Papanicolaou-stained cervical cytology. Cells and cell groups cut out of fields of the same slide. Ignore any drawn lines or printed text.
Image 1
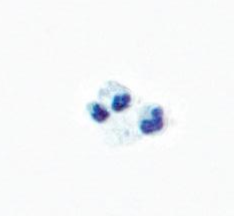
The finding here is polymorphonuclear neutrophil(s).
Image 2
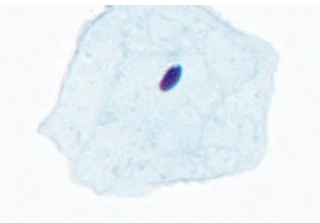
Interpretation: superficial squamous cell(s).
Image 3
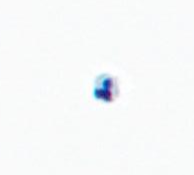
The finding here is polymorphonuclear neutrophil(s).
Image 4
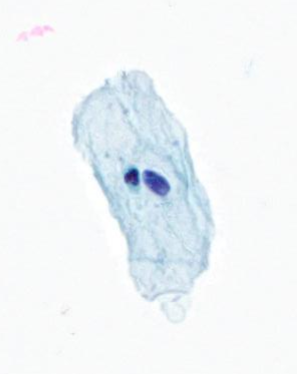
Interpretation: intermediate squamous cell(s).